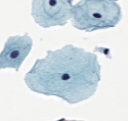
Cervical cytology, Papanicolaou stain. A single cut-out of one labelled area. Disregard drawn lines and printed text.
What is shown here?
Interpretation: intermediate squamous cell(s).